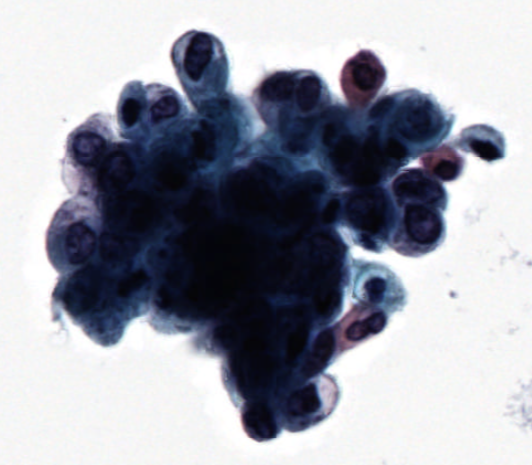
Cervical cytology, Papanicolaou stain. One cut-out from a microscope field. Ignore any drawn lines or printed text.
{"finding": "HSIL", "category": "epithelial cell abnormality, squamous"}